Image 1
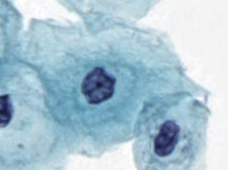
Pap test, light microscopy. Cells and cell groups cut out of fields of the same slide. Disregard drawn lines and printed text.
Interpretation: intermediate squamous cell(s).
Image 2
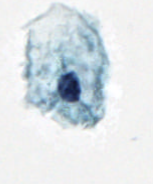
Intermediate squamous cell(s).